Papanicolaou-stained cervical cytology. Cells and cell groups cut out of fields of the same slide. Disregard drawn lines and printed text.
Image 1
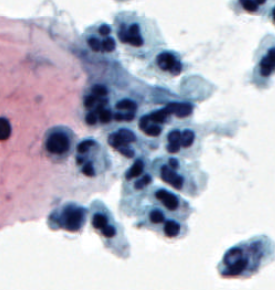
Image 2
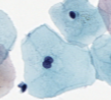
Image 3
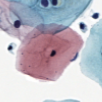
Image 1: polymorphonuclear neutrophil(s)
Image 2: intermediate squamous cell(s)
Image 3: superficial squamous cell(s)